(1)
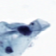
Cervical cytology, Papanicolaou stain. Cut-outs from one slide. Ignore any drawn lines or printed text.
Finding: atypical squamous cells of undetermined significance (ASC-US)
Category: epithelial cell abnormality, squamous
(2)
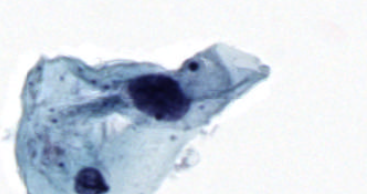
Finding: atypical squamous cells of undetermined significance (ASC-US)
Category: epithelial cell abnormality, squamous
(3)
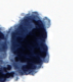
Finding: endocervical glandular cell(s)
Category: normal cellular component
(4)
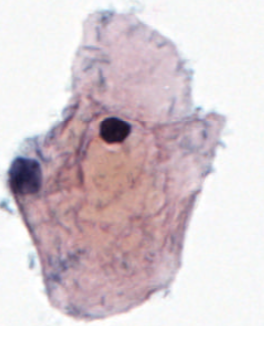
Finding: superficial squamous cell(s)
Category: normal cellular component